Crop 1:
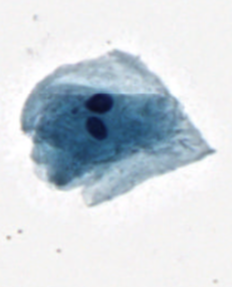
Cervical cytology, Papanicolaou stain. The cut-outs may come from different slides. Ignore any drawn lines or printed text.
Seen here: superficial squamous cell(s) (category: normal cellular component).
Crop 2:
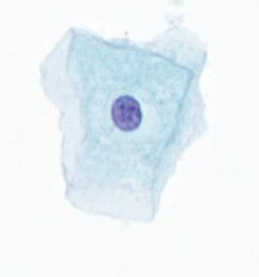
Seen here: intermediate squamous cell(s) (category: normal cellular component).
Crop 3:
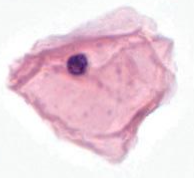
Interpretation: superficial squamous cell(s).
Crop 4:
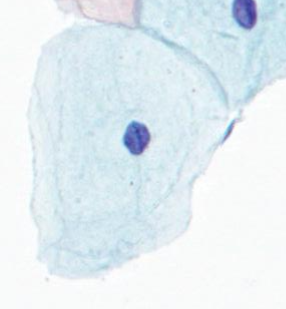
Intermediate squamous cell(s). Category: normal cellular component.
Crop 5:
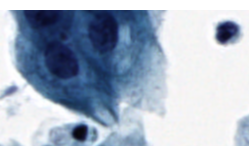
Read as squamous metaplasia.
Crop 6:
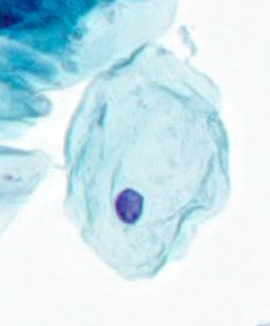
Read as superficial squamous cell(s).